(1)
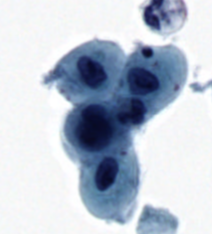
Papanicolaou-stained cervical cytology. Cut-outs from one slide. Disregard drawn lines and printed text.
Seen here: squamous metaplasia (category: non-neoplastic finding).
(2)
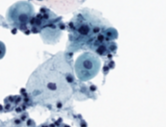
Squamous metaplasia.